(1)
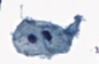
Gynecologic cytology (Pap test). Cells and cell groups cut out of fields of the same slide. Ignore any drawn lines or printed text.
Interpretation: squamous metaplasia.
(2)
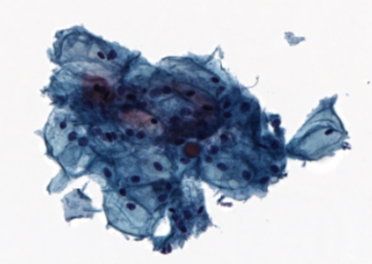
Interpretation: intermediate squamous cell(s).
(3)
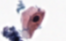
Keratotic change. Category: non-neoplastic finding.
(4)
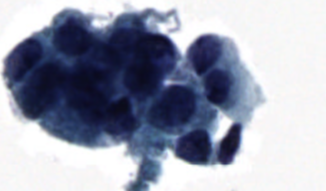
Atypical squamous cells of undetermined significance (ASC-US).
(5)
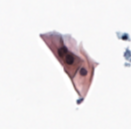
Keratotic change. Category: non-neoplastic finding.